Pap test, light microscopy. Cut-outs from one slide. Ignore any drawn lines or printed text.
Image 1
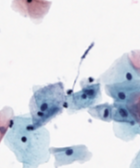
{"finding": "Candida spp.", "category": "organism"}
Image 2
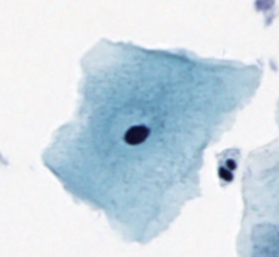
{"finding": "superficial squamous cell(s)", "category": "normal cellular component"}
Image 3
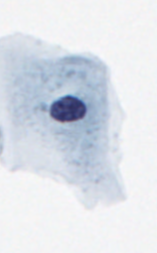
{"finding": "intermediate squamous cell(s)", "category": "normal cellular component"}
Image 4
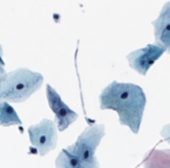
{"finding": "Candida spp.", "category": "organism"}
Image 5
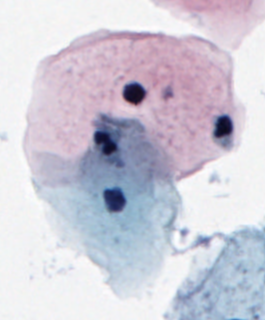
{"finding": "superficial squamous cell(s)", "category": "normal cellular component"}